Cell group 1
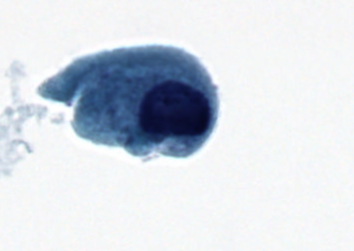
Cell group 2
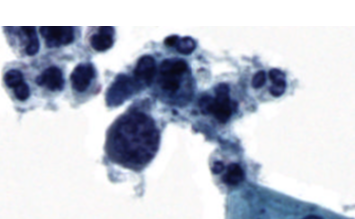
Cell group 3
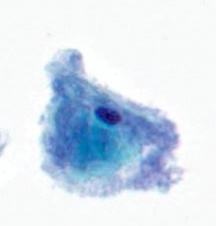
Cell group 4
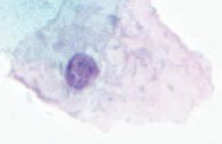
Papanicolaou-stained cervical cytology.
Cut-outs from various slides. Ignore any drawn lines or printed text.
{"cell_group_1": "ASC-H", "cell_group_2": "HSIL", "cell_group_3": "Gardnerella vaginalis", "cell_group_4": "intermediate squamous cell(s)"}